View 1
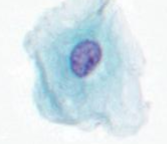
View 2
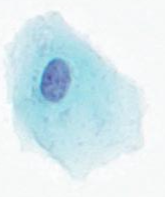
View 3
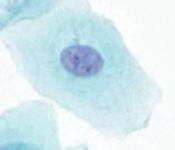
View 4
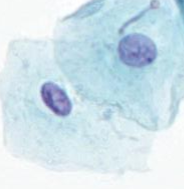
Gynecologic cytology (Pap test).
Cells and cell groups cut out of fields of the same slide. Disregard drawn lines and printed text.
View 1: intermediate squamous cell(s)
View 2: intermediate squamous cell(s)
View 3: intermediate squamous cell(s)
View 4: intermediate squamous cell(s)